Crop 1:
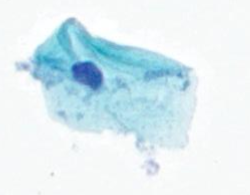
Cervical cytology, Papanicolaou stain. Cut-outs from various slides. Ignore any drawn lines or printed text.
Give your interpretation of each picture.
Read as intermediate squamous cell(s).
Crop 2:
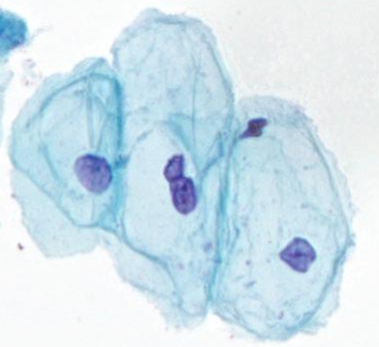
Intermediate squamous cell(s).
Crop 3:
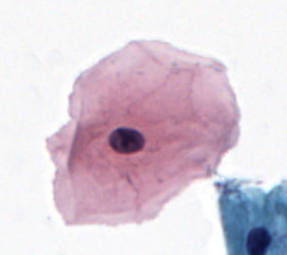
Read as superficial squamous cell(s).
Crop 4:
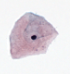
Read as superficial squamous cell(s).
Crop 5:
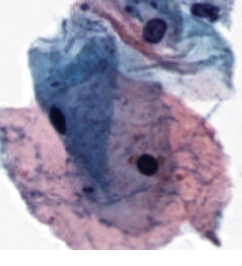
Read as superficial squamous cell(s).